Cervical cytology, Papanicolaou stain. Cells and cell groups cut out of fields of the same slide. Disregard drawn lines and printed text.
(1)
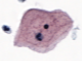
{"finding": "superficial squamous cell(s)", "category": "normal cellular component"}
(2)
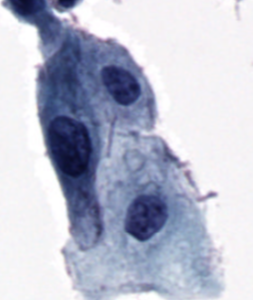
{"finding": "ASC-H", "category": "epithelial cell abnormality, squamous"}
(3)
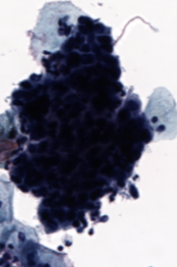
{"finding": "HSIL", "category": "epithelial cell abnormality, squamous"}